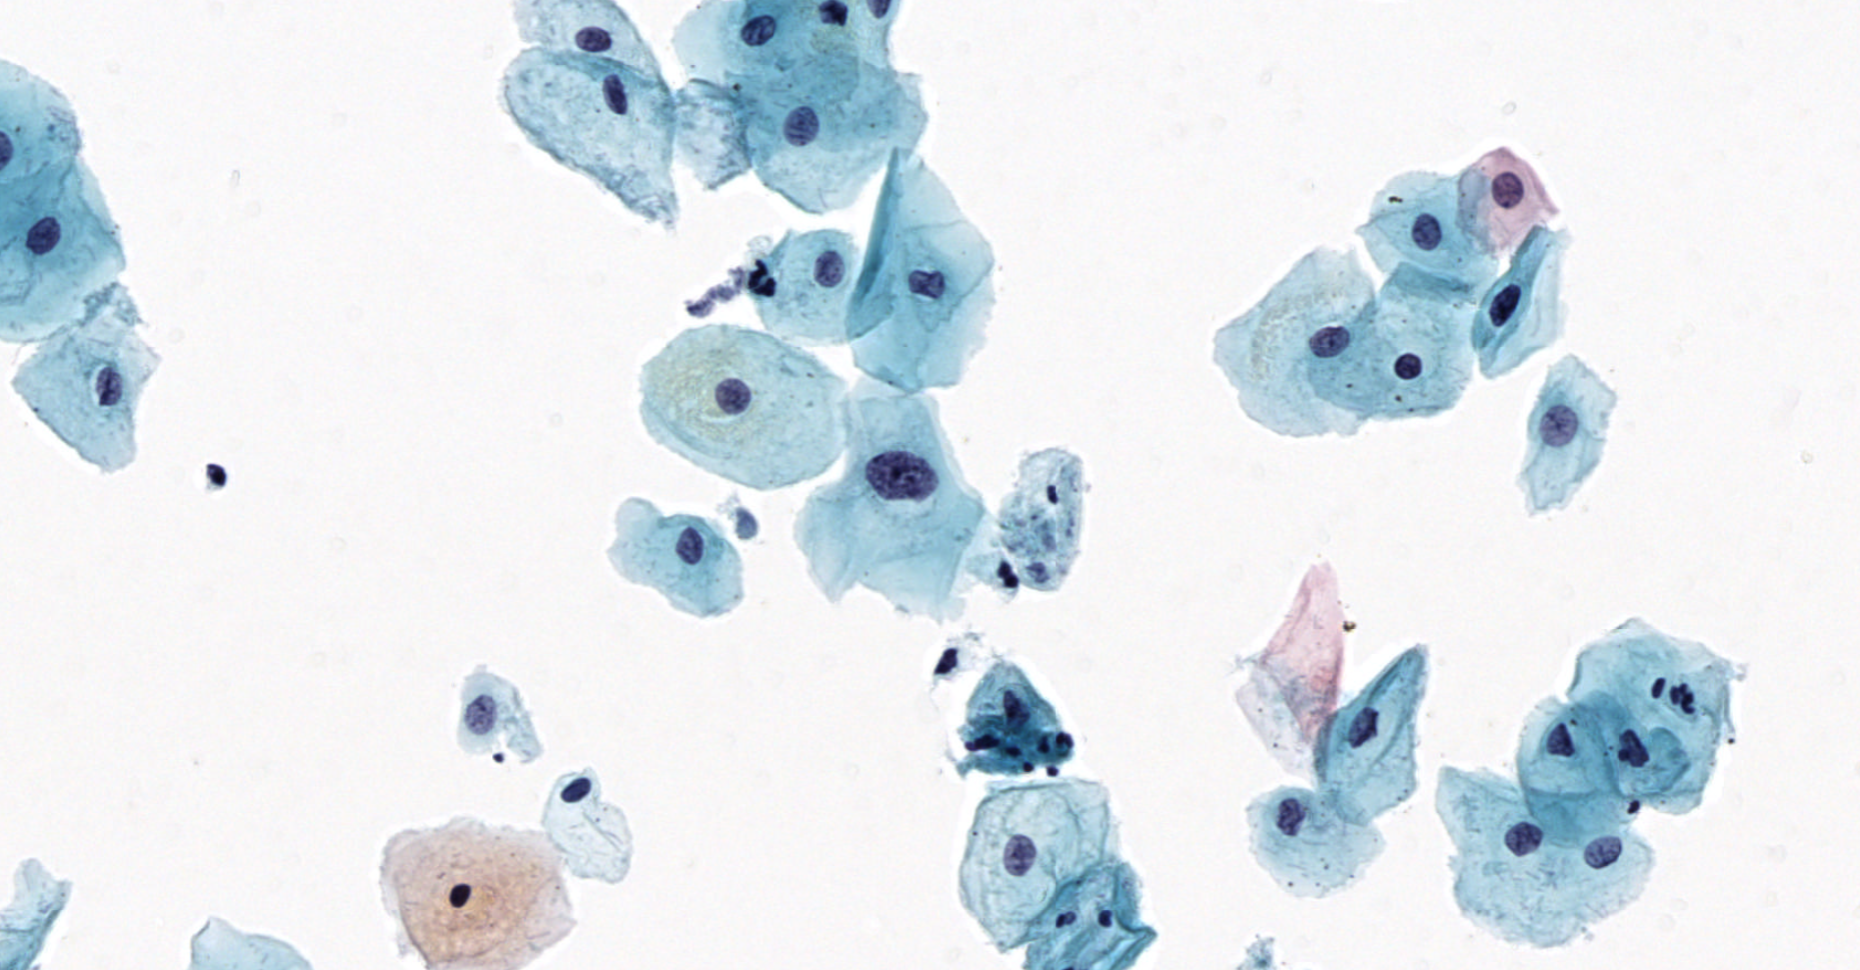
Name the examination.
Cervical cytology, Papanicolaou stain.
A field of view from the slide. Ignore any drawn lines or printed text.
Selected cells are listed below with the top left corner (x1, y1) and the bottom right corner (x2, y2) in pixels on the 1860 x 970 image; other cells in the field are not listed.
1. Intermediate squamous cell(s): x1=0, y1=93, x2=221, y2=521
2. ASC-US: x1=753, y1=360, x2=1016, y2=635
3. Intermediate squamous cell(s): x1=1412, y1=606, x2=1720, y2=967
4. ASC-US: x1=1437, y1=216, x2=1596, y2=368